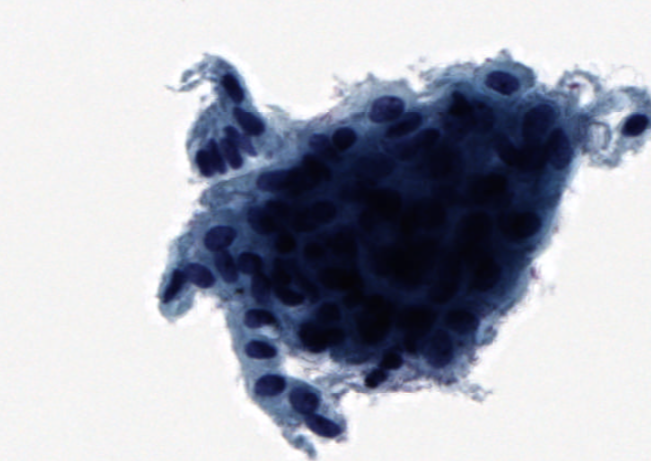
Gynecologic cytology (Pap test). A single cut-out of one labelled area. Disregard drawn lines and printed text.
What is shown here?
This shows endocervical cell(s).